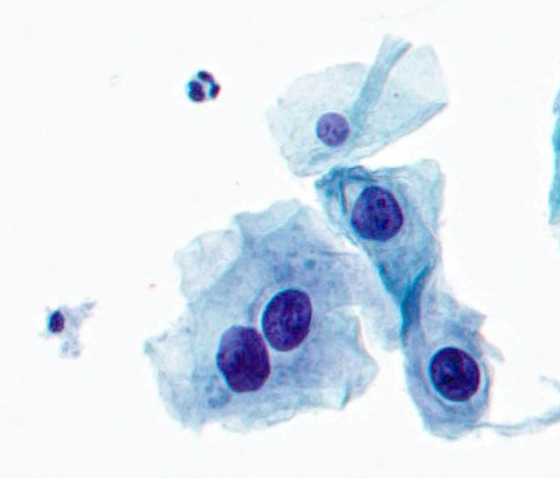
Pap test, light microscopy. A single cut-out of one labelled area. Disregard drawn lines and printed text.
Interpretation: LSIL.